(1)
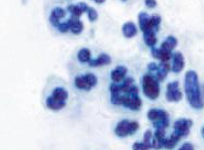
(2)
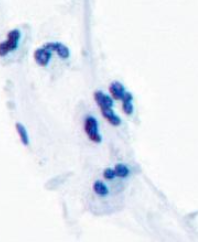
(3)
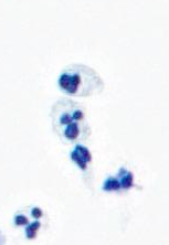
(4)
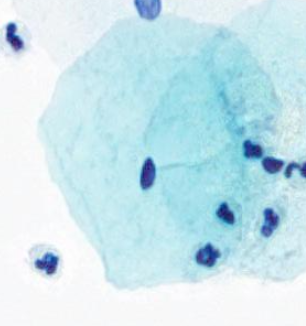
Cervical Pap test under the microscope.
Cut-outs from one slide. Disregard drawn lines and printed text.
Image 1: neutrophil(s)
Image 2: neutrophil(s)
Image 3: neutrophil(s)
Image 4: superficial squamous cell(s)